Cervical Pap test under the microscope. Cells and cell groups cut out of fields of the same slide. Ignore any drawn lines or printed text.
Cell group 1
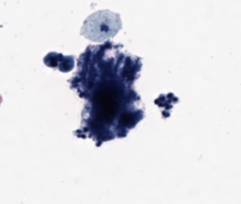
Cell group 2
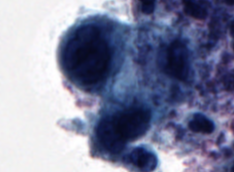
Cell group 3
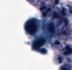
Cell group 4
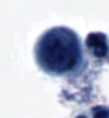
Cell group 1: Actinomyces spp.
Cell group 2: ASC-H
Cell group 3: ASC-H
Cell group 4: ASC-H